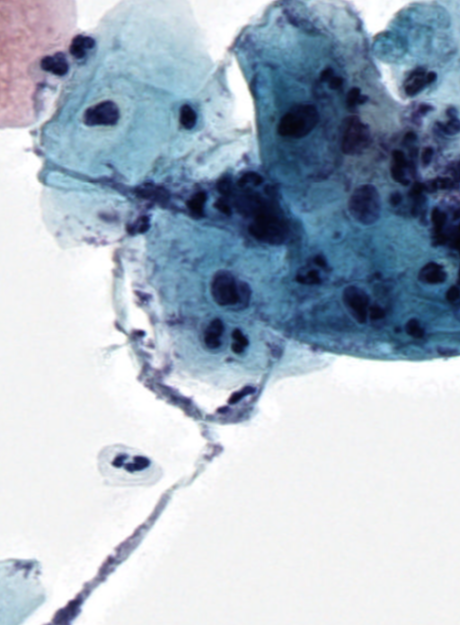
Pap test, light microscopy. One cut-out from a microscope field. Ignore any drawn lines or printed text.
This shows Candida spp.